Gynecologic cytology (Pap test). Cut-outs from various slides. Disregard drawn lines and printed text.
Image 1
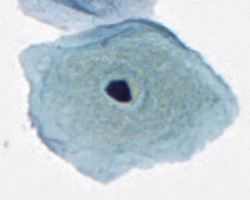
Intermediate squamous cell(s).
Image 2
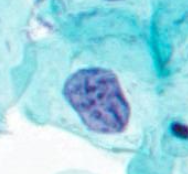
Read as LSIL.
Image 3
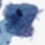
Seen here: Gardnerella vaginalis (shift in flora suggestive of bacterial vaginosis) (category: organism).
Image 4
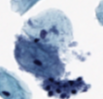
Gardnerella vaginalis (shift in flora suggestive of bacterial vaginosis). Category: organism.
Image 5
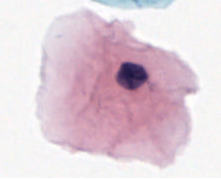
Seen here: superficial squamous cell(s) (category: normal cellular component).
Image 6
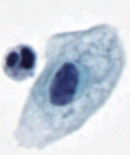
Seen here: intermediate squamous cell(s) (category: normal cellular component).
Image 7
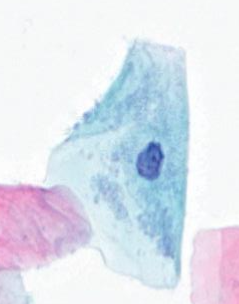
Read as intermediate squamous cell(s).
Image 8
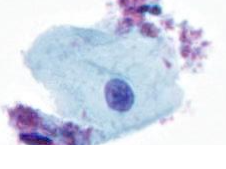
Read as intermediate squamous cell(s).